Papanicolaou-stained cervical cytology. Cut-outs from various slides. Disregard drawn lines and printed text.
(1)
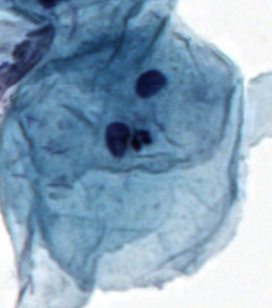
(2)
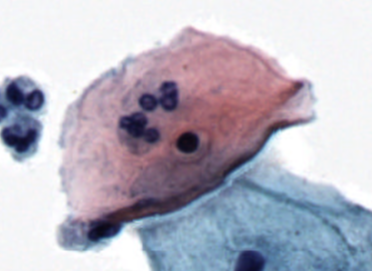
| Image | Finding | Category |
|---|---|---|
| 1 | intermediate squamous cell(s) | normal cellular component |
| 2 | superficial squamous cell(s) | normal cellular component |